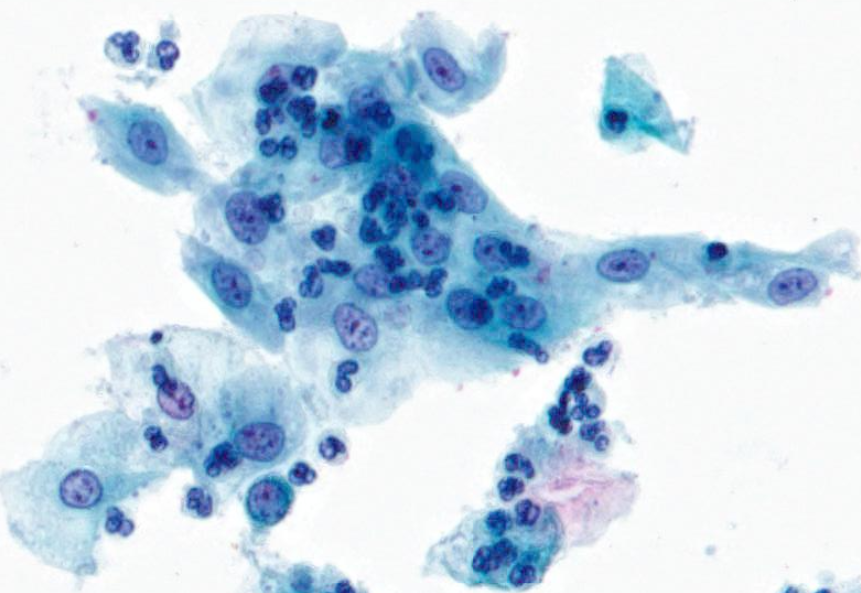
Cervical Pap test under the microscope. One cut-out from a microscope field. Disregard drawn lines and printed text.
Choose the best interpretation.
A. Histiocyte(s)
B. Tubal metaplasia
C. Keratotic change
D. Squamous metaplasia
D. Squamous metaplasia